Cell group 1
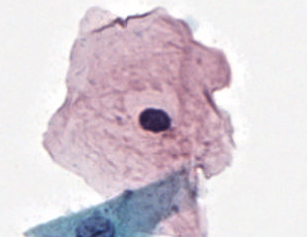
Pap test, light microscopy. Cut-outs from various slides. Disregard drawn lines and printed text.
Superficial squamous cell(s). Category: normal cellular component.
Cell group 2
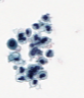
Polymorphonuclear neutrophil(s).
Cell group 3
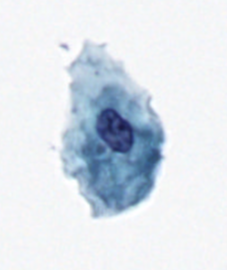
Seen here: intermediate squamous cell(s) (category: normal cellular component).
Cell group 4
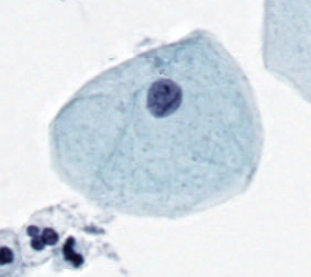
Intermediate squamous cell(s). Category: normal cellular component.
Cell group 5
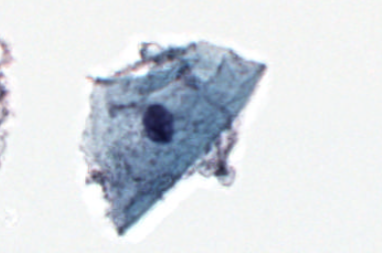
Read as intermediate squamous cell(s).
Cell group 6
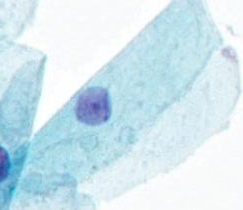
Intermediate squamous cell(s).